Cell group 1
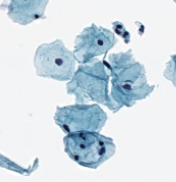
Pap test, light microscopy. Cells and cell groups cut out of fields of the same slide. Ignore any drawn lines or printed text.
Intermediate squamous cell(s). Category: normal cellular component.
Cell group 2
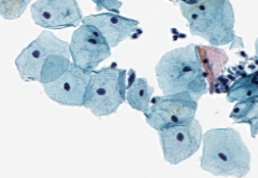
The finding here is intermediate squamous cell(s).
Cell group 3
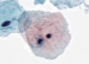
Superficial squamous cell(s). Category: normal cellular component.
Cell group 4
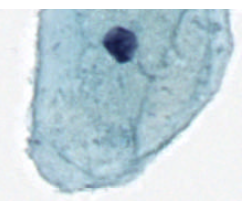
Read as intermediate squamous cell(s).
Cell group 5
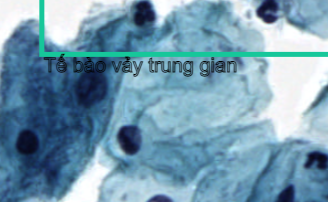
Read as intermediate squamous cell(s).
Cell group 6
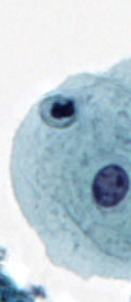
Intermediate squamous cell(s).